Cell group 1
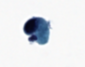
Pap test, light microscopy.
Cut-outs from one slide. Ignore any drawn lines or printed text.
Finding: ASC-H
Category: epithelial cell abnormality, squamous
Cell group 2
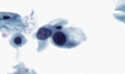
Finding: ASC-H
Category: epithelial cell abnormality, squamous